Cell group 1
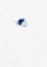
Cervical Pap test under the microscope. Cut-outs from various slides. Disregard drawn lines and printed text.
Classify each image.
The finding here is polymorphonuclear neutrophil(s).
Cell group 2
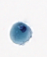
Interpretation: parabasal cell(s).
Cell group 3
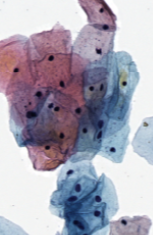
Seen here: superficial squamous cell(s) (category: normal cellular component).
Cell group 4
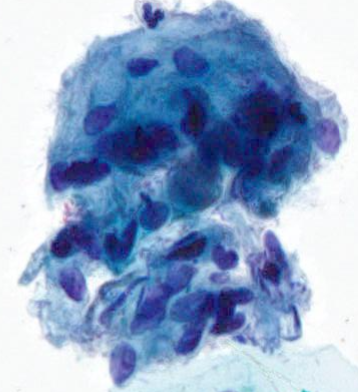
Read as endocervical cells with repair.